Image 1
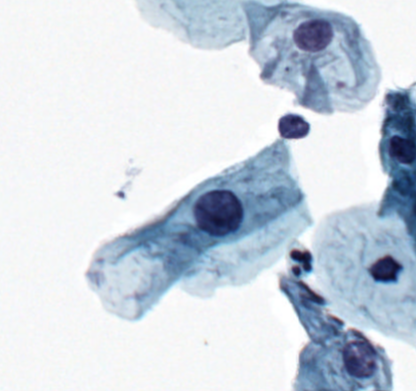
Papanicolaou-stained cervical cytology.
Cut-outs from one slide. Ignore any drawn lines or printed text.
Seen here: ASC-US (category: epithelial cell abnormality, squamous).
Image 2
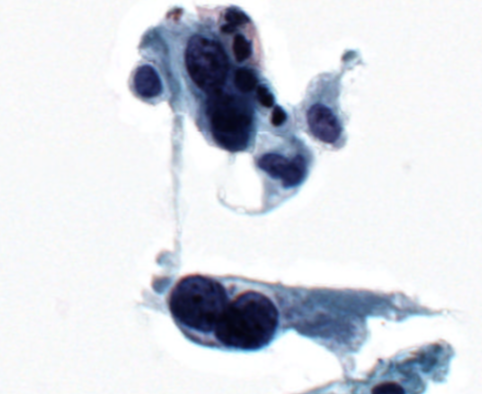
This shows high-grade squamous intraepithelial lesion (HSIL).
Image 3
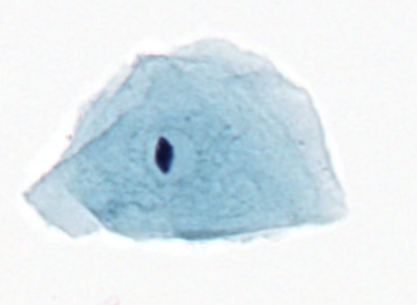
Superficial squamous cell(s). Category: normal cellular component.
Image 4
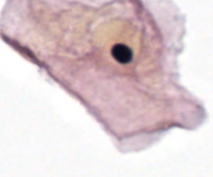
The finding here is superficial squamous cell(s).
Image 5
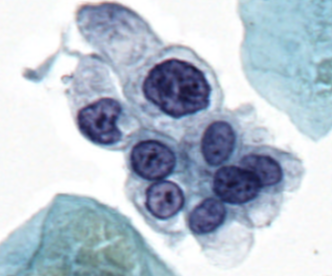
High-grade squamous intraepithelial lesion (HSIL). Category: epithelial cell abnormality, squamous.
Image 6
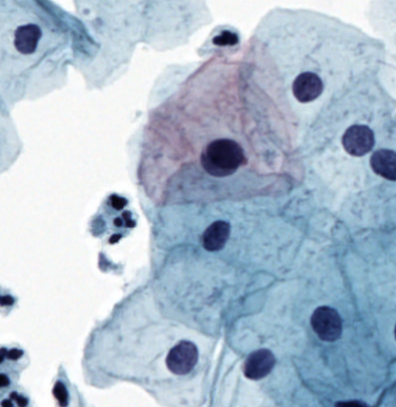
Read as intermediate squamous cell(s).